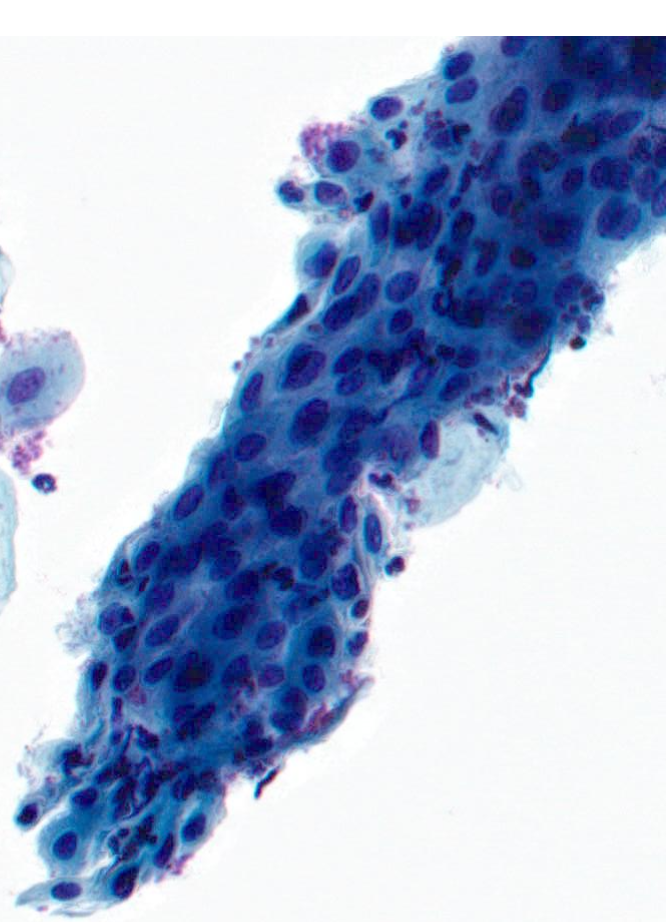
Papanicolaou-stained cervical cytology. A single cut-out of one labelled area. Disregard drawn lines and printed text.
This shows squamous metaplasia.